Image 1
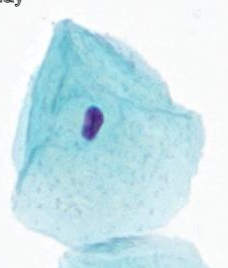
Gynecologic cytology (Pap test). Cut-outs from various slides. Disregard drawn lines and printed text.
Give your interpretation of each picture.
Seen here: superficial squamous cell(s) (category: normal cellular component).
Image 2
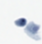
The finding here is Trichomonas vaginalis.
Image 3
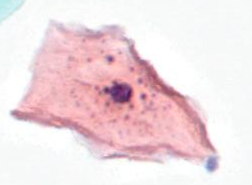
Read as superficial squamous cell(s).
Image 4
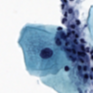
Atypical squamous cells of undetermined significance (ASC-US).
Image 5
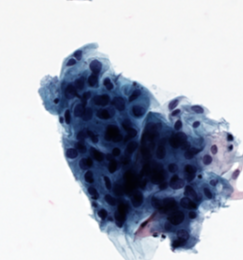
High-grade squamous intraepithelial lesion (HSIL). Category: epithelial cell abnormality, squamous.
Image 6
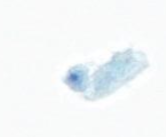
The finding here is Trichomonas vaginalis.
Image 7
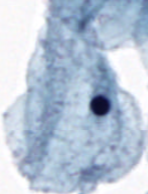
Read as superficial squamous cell(s).
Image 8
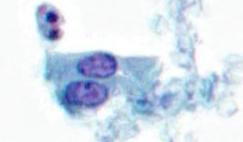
Read as endocervical glandular cell(s).